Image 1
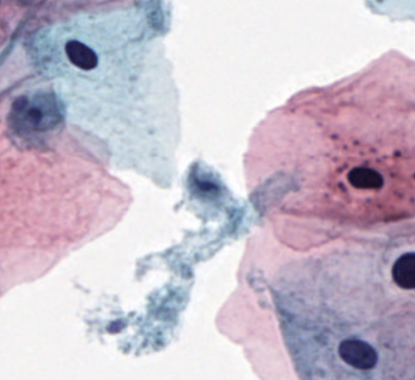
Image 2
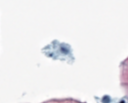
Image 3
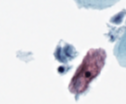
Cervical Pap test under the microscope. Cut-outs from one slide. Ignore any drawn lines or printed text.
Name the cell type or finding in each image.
Image 1: Trichomonas vaginalis
Image 2: Trichomonas vaginalis
Image 3: Trichomonas vaginalis